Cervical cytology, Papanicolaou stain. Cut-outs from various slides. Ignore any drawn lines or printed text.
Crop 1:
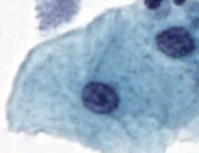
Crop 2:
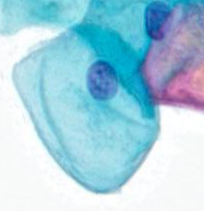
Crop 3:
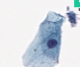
Crop 1: intermediate squamous cell(s)
Crop 2: intermediate squamous cell(s)
Crop 3: intermediate squamous cell(s)